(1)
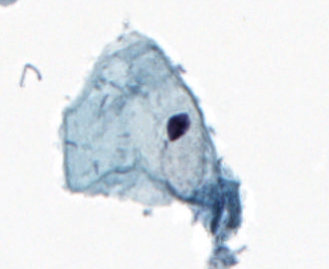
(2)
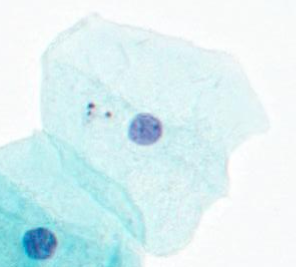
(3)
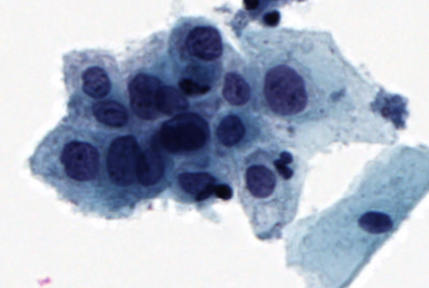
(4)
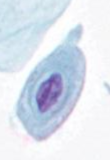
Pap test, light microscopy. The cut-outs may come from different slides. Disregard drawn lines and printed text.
Image 1: superficial squamous cell(s)
Image 2: intermediate squamous cell(s)
Image 3: ASC-US
Image 4: squamous metaplasia